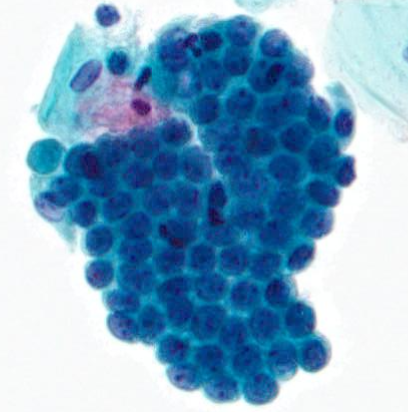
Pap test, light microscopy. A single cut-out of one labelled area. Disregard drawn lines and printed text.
{"finding": "endocervical cell(s)", "category": "normal cellular component"}